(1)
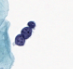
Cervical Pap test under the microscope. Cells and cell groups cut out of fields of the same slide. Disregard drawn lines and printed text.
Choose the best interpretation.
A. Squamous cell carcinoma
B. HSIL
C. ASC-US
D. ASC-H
B. HSIL
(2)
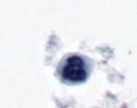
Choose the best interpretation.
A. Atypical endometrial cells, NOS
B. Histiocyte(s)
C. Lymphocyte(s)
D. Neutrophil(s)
D. Neutrophil(s)